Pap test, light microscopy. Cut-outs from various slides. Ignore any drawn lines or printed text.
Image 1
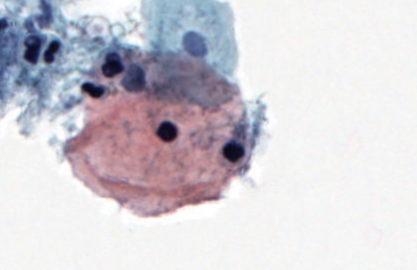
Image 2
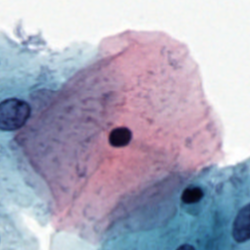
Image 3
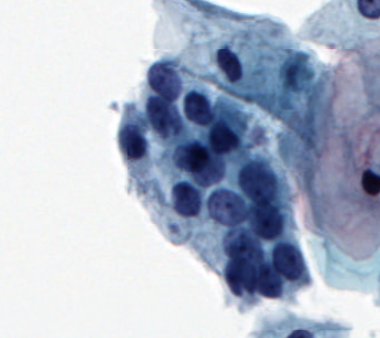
Image 1: superficial squamous cell(s)
Image 2: superficial squamous cell(s)
Image 3: squamous cell(s) with repair